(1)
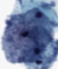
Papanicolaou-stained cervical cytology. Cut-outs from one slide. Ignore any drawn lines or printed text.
Gardnerella vaginalis.
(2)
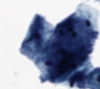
Interpretation: Gardnerella vaginalis.
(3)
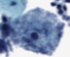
Gardnerella vaginalis. Category: organism.
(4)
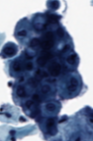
Seen here: endocervical glandular cell(s) (category: normal cellular component).
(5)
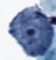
The finding here is Gardnerella vaginalis.